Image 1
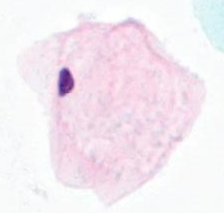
Cervical Pap test under the microscope.
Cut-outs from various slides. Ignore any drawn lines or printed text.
{"finding": "superficial squamous cell(s)", "category": "normal cellular component"}
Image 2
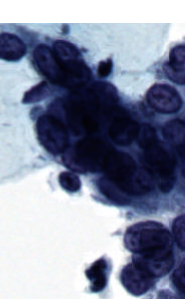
{"finding": "HSIL", "category": "epithelial cell abnormality, squamous"}
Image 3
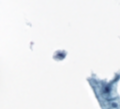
{"finding": "Trichomonas vaginalis", "category": "organism"}
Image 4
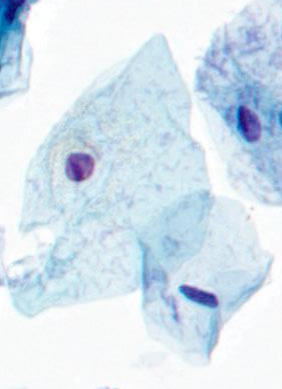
{"finding": "ASC-US", "category": "epithelial cell abnormality, squamous"}
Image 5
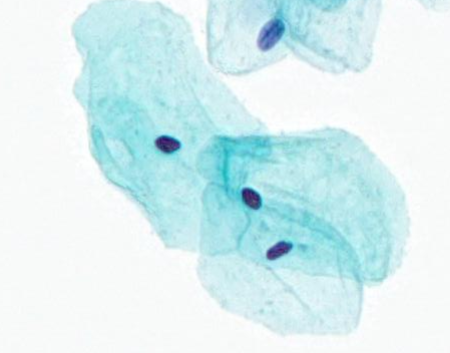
{"finding": "superficial squamous cell(s)", "category": "normal cellular component"}